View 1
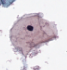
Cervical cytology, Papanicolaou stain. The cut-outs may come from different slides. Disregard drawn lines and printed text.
{"finding": "superficial squamous cell(s)", "category": "normal cellular component"}
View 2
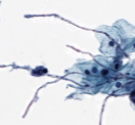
{"finding": "Candida spp.", "category": "organism"}